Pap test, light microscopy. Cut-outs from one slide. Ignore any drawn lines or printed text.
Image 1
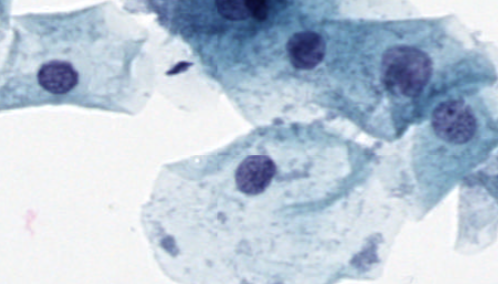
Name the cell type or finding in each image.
This shows intermediate squamous cell(s).
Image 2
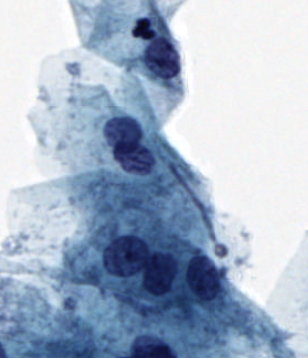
Candida spp. Category: organism.
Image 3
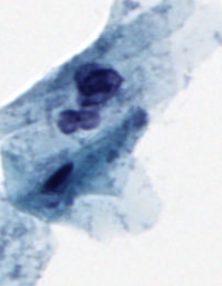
Intermediate squamous cell(s). Category: normal cellular component.
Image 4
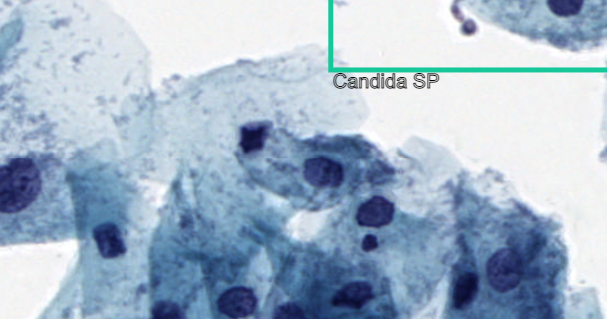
The finding here is intermediate squamous cell(s).
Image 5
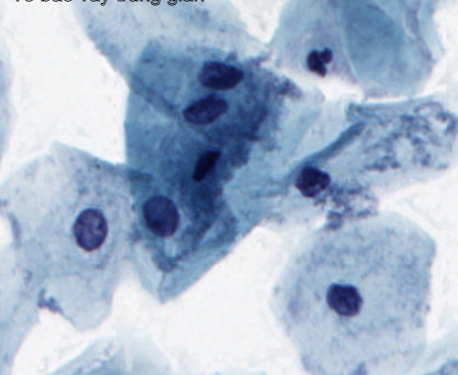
Intermediate squamous cell(s).
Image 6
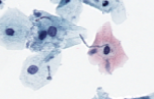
Interpretation: Candida spp.